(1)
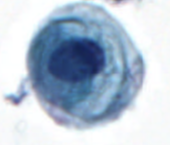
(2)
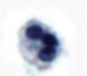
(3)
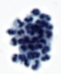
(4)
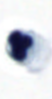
Pap test, light microscopy.
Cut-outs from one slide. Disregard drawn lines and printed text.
Image 1: parabasal cell(s)
Image 2: neutrophil(s)
Image 3: neutrophil(s)
Image 4: neutrophil(s)